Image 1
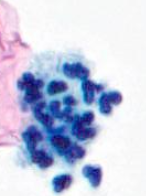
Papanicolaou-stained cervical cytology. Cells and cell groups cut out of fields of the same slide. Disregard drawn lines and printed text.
Polymorphonuclear neutrophil(s).
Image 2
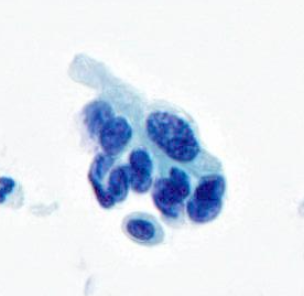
Adenocarcinoma in situ (AIS). Category: epithelial cell abnormality, glandular.
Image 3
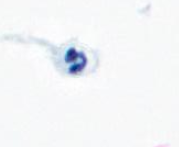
Read as polymorphonuclear neutrophil(s).
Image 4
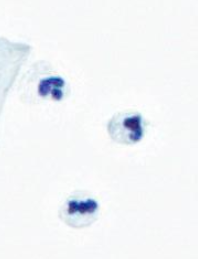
The finding here is polymorphonuclear neutrophil(s).
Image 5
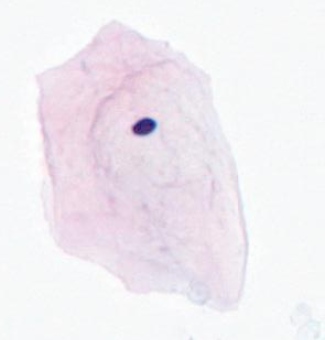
Superficial squamous cell(s). Category: normal cellular component.
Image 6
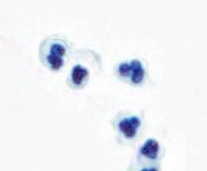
This shows polymorphonuclear neutrophil(s).
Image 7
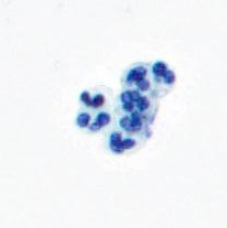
Interpretation: polymorphonuclear neutrophil(s).
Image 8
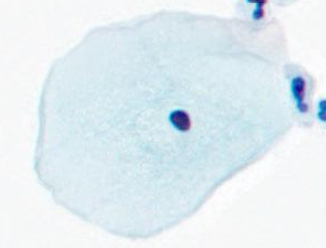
Superficial squamous cell(s). Category: normal cellular component.